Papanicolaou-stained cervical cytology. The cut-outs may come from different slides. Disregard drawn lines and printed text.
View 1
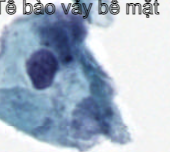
Finding: intermediate squamous cell(s)
Category: normal cellular component
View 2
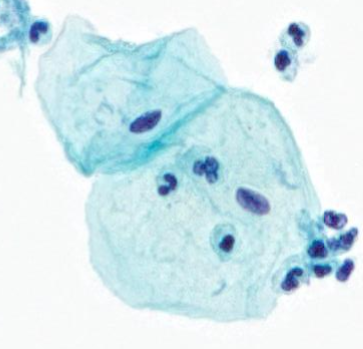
Finding: intermediate squamous cell(s)
Category: normal cellular component